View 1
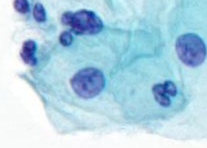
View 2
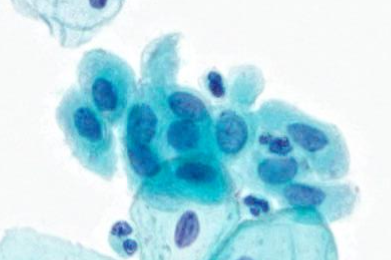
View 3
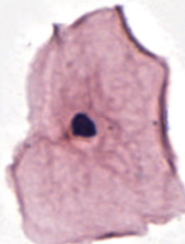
Gynecologic cytology (Pap test).
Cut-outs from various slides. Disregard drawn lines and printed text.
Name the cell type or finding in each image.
View 1: intermediate squamous cell(s)
View 2: squamous metaplasia
View 3: superficial squamous cell(s)